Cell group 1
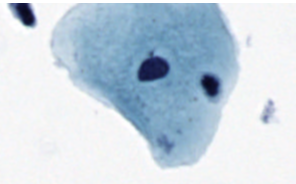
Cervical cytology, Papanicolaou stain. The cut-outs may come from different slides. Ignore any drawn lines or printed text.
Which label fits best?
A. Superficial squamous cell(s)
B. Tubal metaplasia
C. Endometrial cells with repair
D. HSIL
A. Superficial squamous cell(s)
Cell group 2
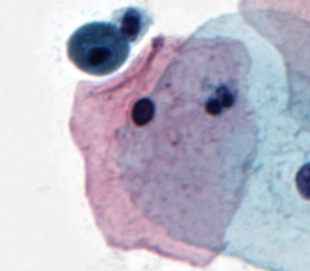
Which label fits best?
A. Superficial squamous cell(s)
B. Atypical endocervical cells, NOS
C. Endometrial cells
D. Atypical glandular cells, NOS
A. Superficial squamous cell(s)
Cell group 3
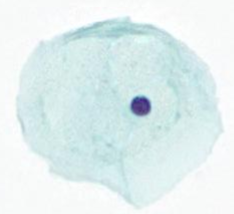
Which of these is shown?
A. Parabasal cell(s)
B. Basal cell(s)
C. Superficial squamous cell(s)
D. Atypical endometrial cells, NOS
C. Superficial squamous cell(s)